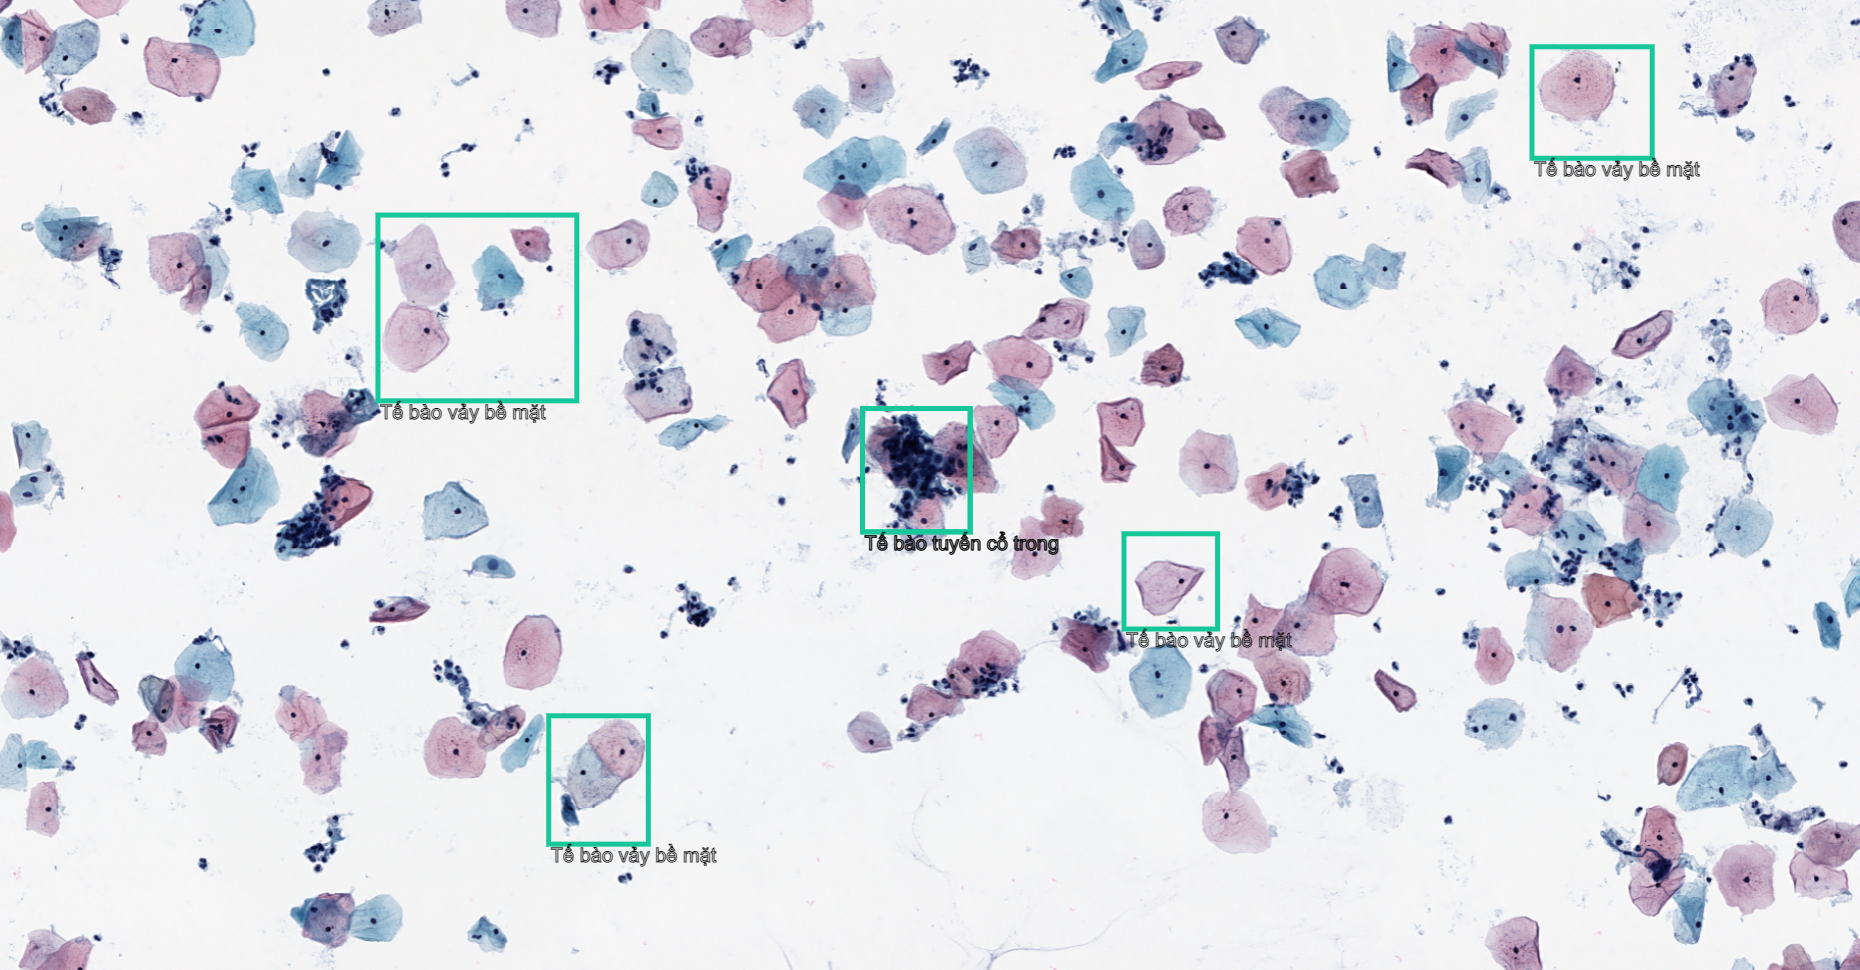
Cervical cytology, Papanicolaou stain.
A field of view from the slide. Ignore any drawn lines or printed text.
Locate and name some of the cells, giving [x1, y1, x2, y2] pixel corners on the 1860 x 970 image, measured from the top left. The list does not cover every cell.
Polymorphonuclear neutrophil(s) at [163, 814, 236, 921]
Superficial squamous cell(s) at [269, 193, 371, 279]
Polymorphonuclear neutrophil(s) at [308, 588, 405, 661]
Superficial squamous cell(s) at [378, 215, 577, 401]
Intermediate squamous cell(s) at [454, 542, 538, 583]
Superficial squamous cell(s) at [468, 591, 594, 698]
Superficial squamous cell(s) at [549, 716, 648, 844]
Polymorphonuclear neutrophil(s) at [648, 613, 683, 652]
Polymorphonuclear neutrophil(s) at [714, 437, 818, 511]
Superficial squamous cell(s) at [787, 119, 967, 265]
Endocervical glandular cell(s) at [863, 409, 970, 532]
Polymorphonuclear neutrophil(s) at [1045, 330, 1096, 385]
Superficial squamous cell(s) at [1124, 534, 1218, 629]
Superficial squamous cell(s) at [1147, 176, 1228, 236]
Superficial squamous cell(s) at [1365, 666, 1432, 722]
Polymorphonuclear neutrophil(s) at [1417, 786, 1457, 845]
Superficial squamous cell(s) at [1532, 47, 1652, 158]
Polymorphonuclear neutrophil(s) at [1596, 219, 1660, 312]